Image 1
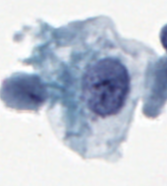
Cervical Pap test under the microscope.
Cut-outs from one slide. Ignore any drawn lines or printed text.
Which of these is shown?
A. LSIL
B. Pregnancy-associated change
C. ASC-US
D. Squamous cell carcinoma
C. ASC-US
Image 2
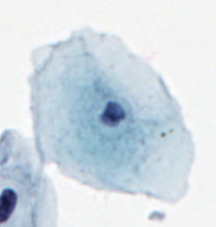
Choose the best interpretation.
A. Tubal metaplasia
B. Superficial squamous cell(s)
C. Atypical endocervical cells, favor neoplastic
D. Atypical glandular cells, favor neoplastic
B. Superficial squamous cell(s)